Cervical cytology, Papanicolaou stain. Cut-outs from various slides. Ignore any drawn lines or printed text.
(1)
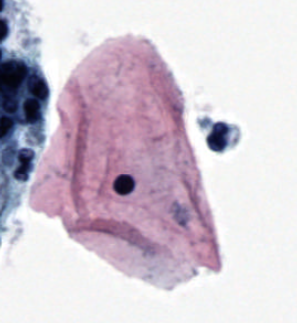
{"finding": "superficial squamous cell(s)", "category": "normal cellular component"}
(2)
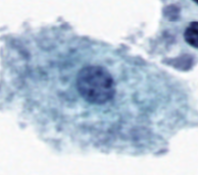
{"finding": "intermediate squamous cell(s)", "category": "normal cellular component"}
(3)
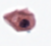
{"finding": "keratotic change", "category": "non-neoplastic finding"}